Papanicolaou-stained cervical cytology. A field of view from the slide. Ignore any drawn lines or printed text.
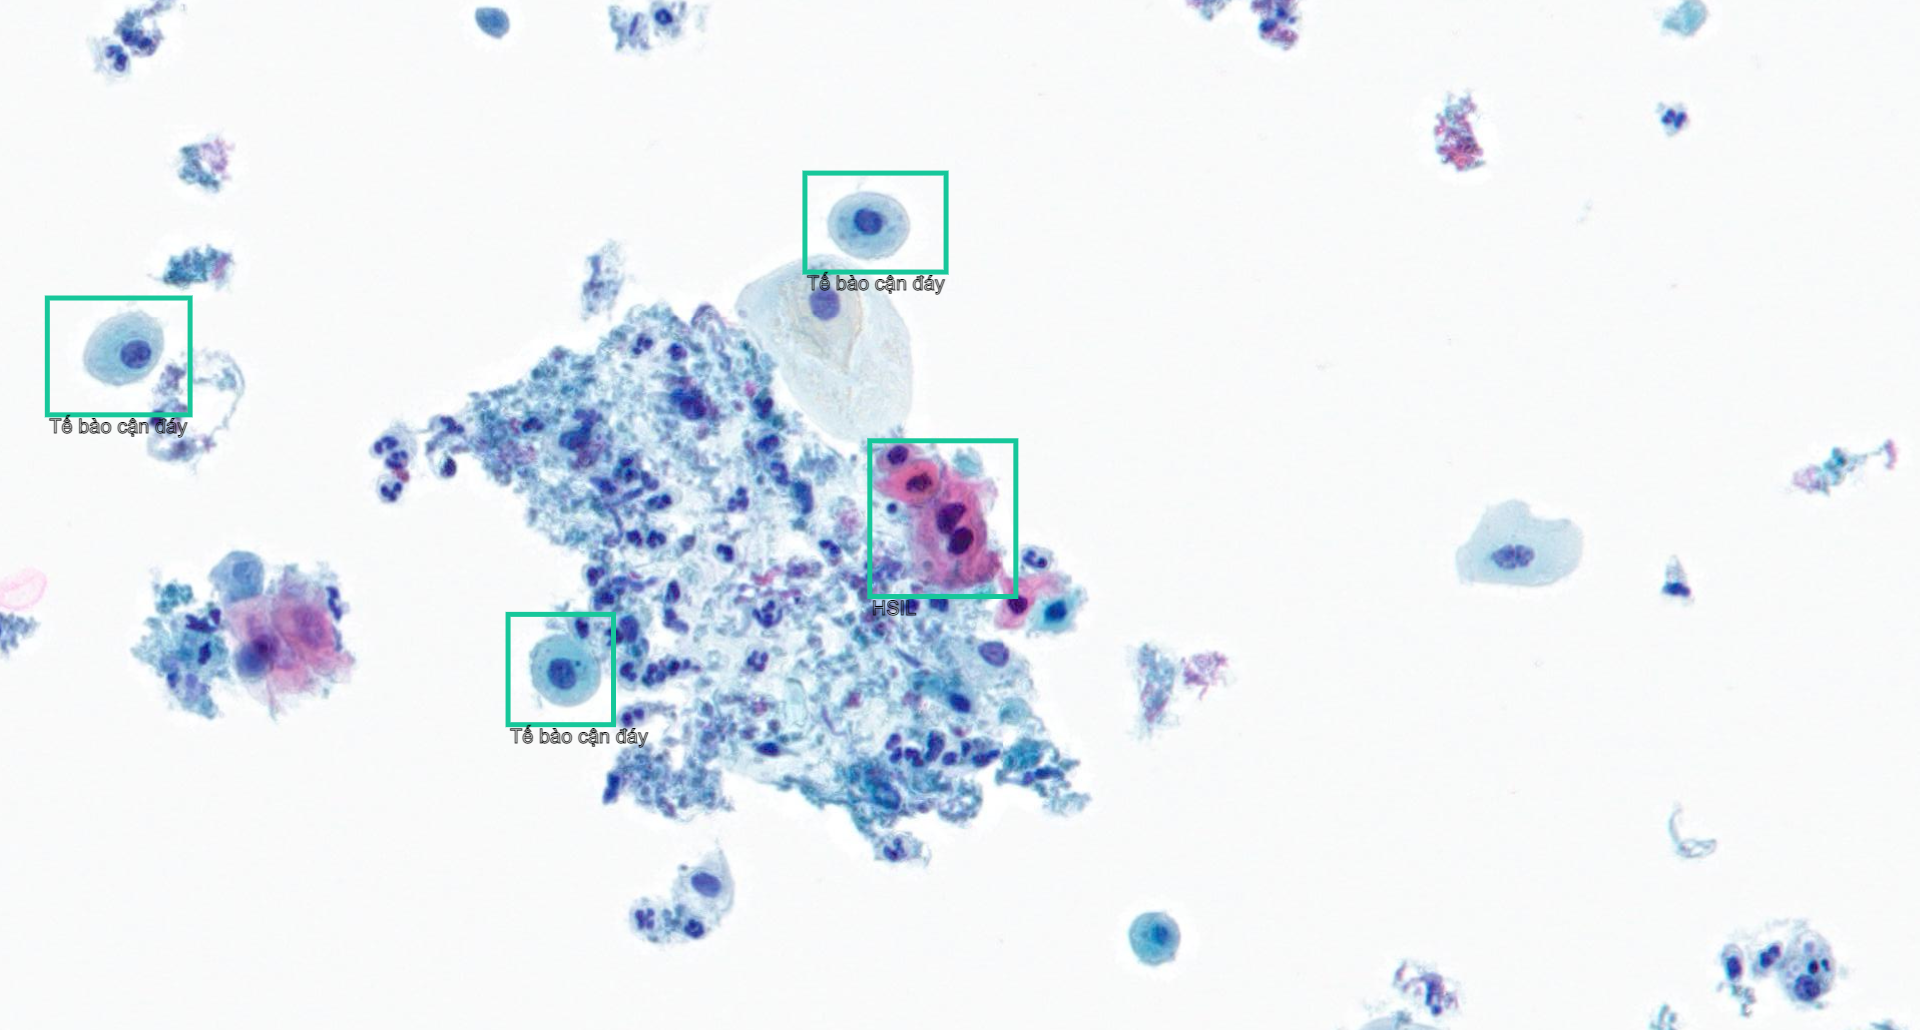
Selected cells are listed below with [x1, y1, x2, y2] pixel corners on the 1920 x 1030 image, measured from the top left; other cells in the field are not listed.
- [47, 298, 190, 415]: parabasal cell(s)
- [508, 614, 614, 725]: parabasal cell(s)
- [805, 173, 946, 272]: parabasal cell(s)
- [870, 441, 1016, 597]: squamous cell carcinoma (SCC)
- [1408, 449, 1605, 624]: intermediate squamous cell(s)
- [1649, 84, 1715, 150]: polymorphonuclear neutrophil(s)